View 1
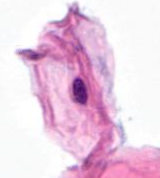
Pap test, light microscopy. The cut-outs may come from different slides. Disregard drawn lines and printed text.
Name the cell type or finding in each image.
The finding here is superficial squamous cell(s).
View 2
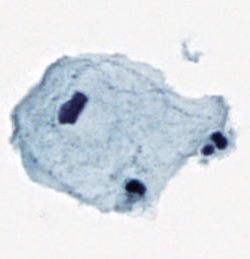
Read as superficial squamous cell(s).
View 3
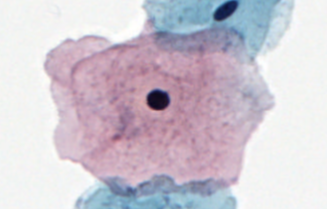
Superficial squamous cell(s).
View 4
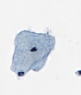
Intermediate squamous cell(s). Category: normal cellular component.